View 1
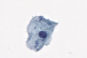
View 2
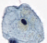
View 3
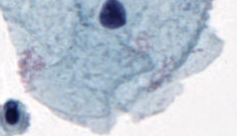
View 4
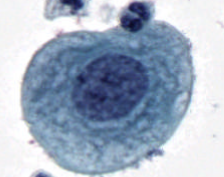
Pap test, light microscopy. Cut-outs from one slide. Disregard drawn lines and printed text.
View 1: intermediate squamous cell(s)
View 2: intermediate squamous cell(s)
View 3: intermediate squamous cell(s)
View 4: parabasal cell(s)